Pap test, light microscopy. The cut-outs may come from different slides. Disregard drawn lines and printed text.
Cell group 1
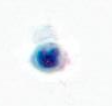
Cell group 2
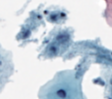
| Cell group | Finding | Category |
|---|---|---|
| 1 | neutrophil(s) | - |
| 2 | Trichomonas vaginalis | organism |